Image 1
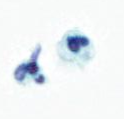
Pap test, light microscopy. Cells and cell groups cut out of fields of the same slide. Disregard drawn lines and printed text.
Interpretation: polymorphonuclear neutrophil(s).
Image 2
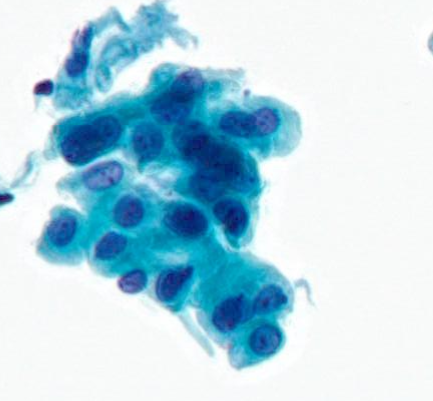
Seen here: squamous metaplasia (category: non-neoplastic finding).
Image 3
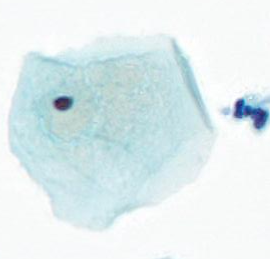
Seen here: superficial squamous cell(s) (category: normal cellular component).
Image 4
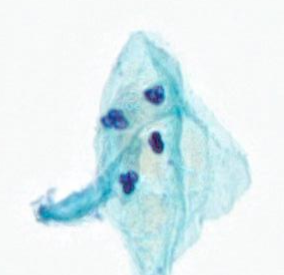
This shows superficial squamous cell(s).
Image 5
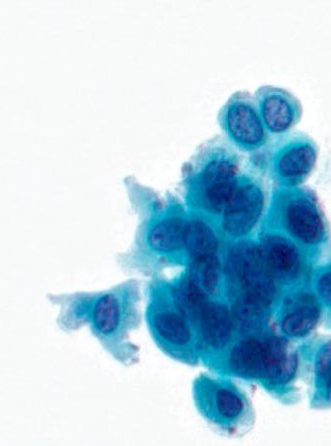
Read as squamous metaplasia.